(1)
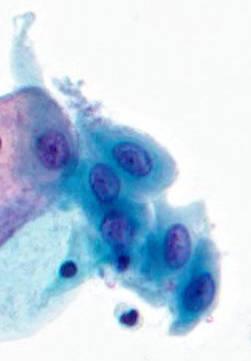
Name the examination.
Pap test, light microscopy.
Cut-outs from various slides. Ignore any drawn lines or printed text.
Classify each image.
Squamous metaplasia. Category: non-neoplastic finding.
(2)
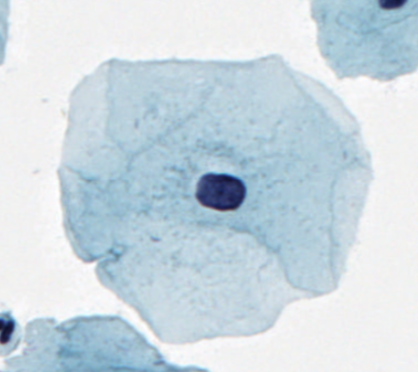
Read as intermediate squamous cell(s).
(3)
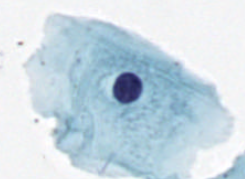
Seen here: intermediate squamous cell(s) (category: normal cellular component).
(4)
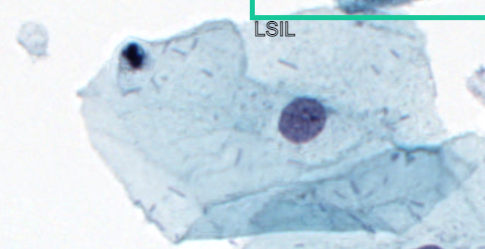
Intermediate squamous cell(s).
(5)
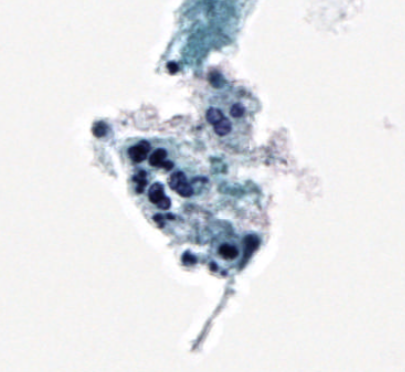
Neutrophil(s).